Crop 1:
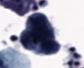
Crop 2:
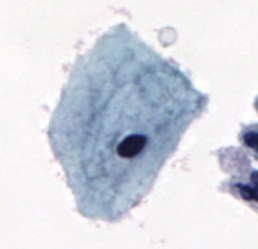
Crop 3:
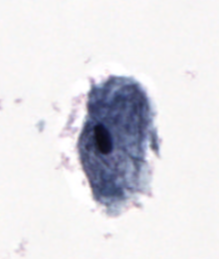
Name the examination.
Gynecologic cytology (Pap test).
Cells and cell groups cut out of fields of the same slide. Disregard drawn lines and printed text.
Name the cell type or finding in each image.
Crop 1: cellular changes consistent with herpes simplex virus
Crop 2: superficial squamous cell(s)
Crop 3: superficial squamous cell(s)